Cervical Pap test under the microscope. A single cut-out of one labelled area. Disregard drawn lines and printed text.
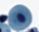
Finding: parabasal cell(s)
Category: normal cellular component